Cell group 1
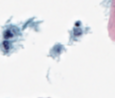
Papanicolaou-stained cervical cytology.
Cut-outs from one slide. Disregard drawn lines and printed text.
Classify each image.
Read as Trichomonas vaginalis.
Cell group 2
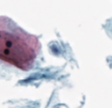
The finding here is Trichomonas vaginalis.
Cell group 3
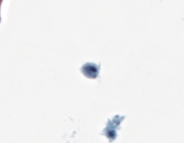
Trichomonas vaginalis. Category: organism.
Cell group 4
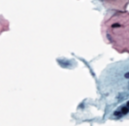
The finding here is Trichomonas vaginalis.
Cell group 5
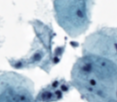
Interpretation: Trichomonas vaginalis.